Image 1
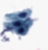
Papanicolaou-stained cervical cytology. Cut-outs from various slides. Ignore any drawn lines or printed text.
Squamous metaplasia.
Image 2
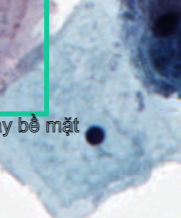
Superficial squamous cell(s). Category: normal cellular component.
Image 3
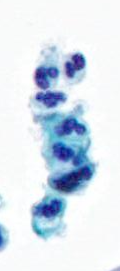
This shows polymorphonuclear neutrophil(s).
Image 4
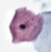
Seen here: superficial squamous cell(s) (category: normal cellular component).
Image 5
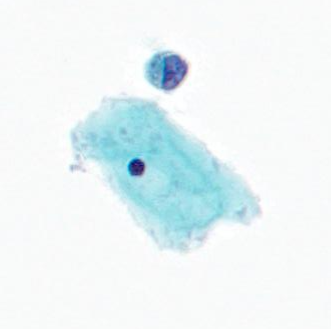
Seen here: superficial squamous cell(s) (category: normal cellular component).